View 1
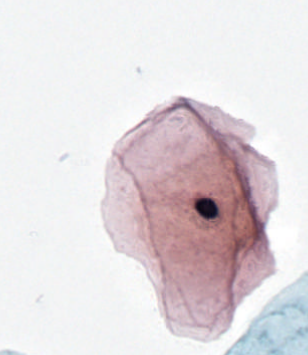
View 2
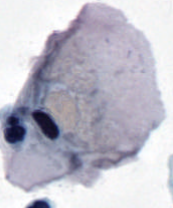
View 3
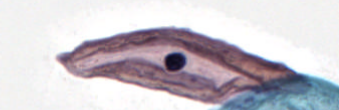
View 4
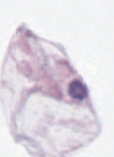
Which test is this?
Pap test, light microscopy.
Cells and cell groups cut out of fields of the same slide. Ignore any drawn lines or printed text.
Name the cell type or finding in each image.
View 1: superficial squamous cell(s)
View 2: superficial squamous cell(s)
View 3: superficial squamous cell(s)
View 4: superficial squamous cell(s)